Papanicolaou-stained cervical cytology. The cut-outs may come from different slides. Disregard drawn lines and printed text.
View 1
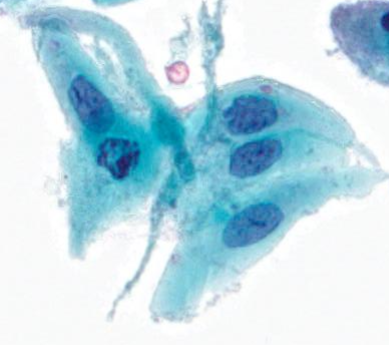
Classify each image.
Squamous metaplasia. Category: non-neoplastic finding.
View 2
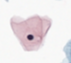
This shows superficial squamous cell(s).
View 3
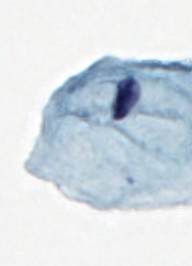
The finding here is superficial squamous cell(s).
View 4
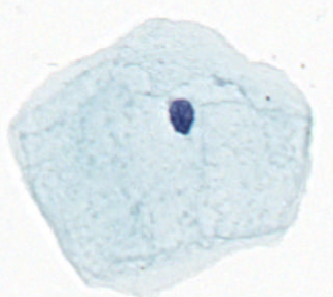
Interpretation: superficial squamous cell(s).
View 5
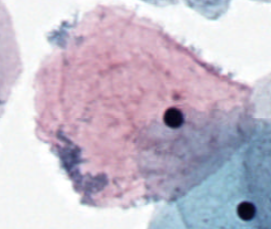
Seen here: superficial squamous cell(s) (category: normal cellular component).
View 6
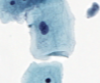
Interpretation: intermediate squamous cell(s).